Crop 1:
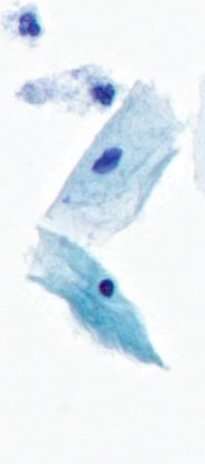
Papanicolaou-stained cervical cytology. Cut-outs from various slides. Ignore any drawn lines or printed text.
Read as superficial squamous cell(s).
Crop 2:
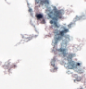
Interpretation: fungal organisms morphologically consistent with Candida spp.
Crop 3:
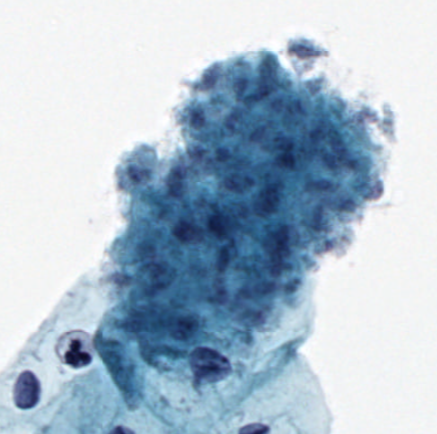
Seen here: Trichomonas vaginalis (category: organism).
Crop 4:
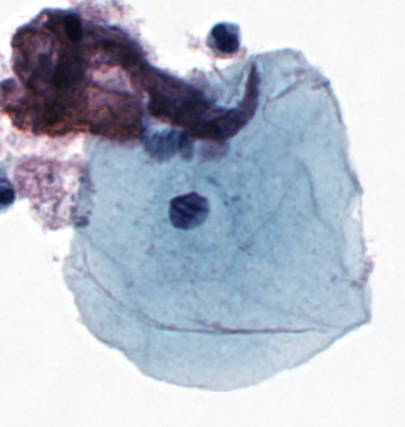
The finding here is intermediate squamous cell(s).
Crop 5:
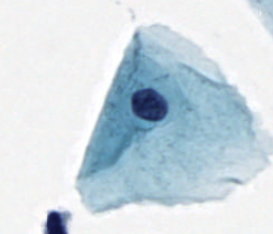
Seen here: intermediate squamous cell(s) (category: normal cellular component).
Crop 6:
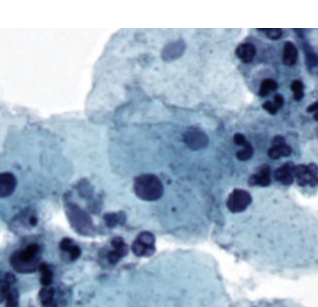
The finding here is intermediate squamous cell(s).
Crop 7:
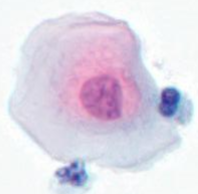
Interpretation: keratotic change.
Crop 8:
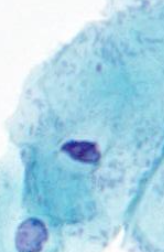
This shows Gardnerella vaginalis (shift in flora suggestive of bacterial vaginosis).